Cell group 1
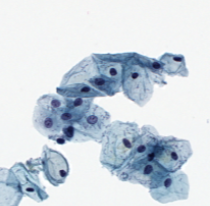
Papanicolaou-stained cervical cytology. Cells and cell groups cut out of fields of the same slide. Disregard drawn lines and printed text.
This shows intermediate squamous cell(s).
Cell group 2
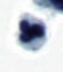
Read as polymorphonuclear neutrophil(s).
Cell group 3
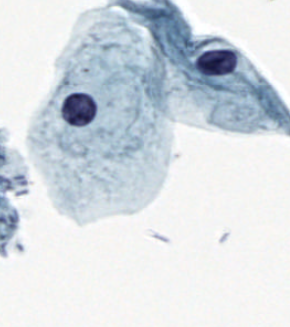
Intermediate squamous cell(s).
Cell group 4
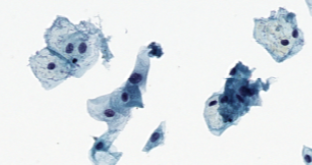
Interpretation: intermediate squamous cell(s).
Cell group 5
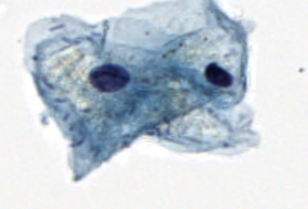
The finding here is intermediate squamous cell(s).
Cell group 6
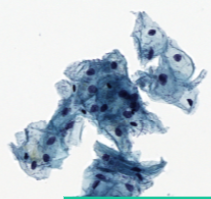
The finding here is intermediate squamous cell(s).
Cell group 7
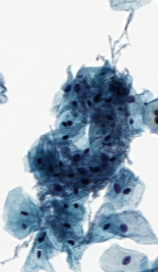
Interpretation: Candida spp.
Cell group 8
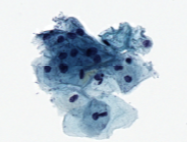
This shows intermediate squamous cell(s).